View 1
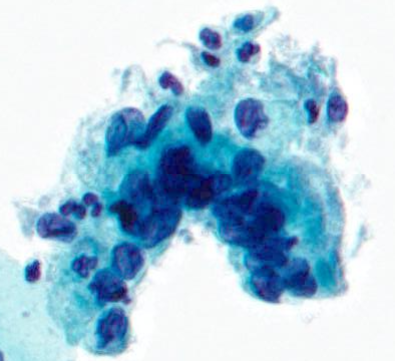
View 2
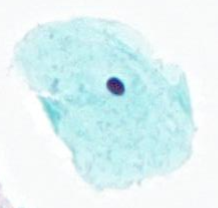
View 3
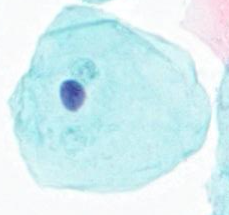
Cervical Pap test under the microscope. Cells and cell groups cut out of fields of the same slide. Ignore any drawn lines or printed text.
View 1: endocervical cell(s)
View 2: superficial squamous cell(s)
View 3: intermediate squamous cell(s)